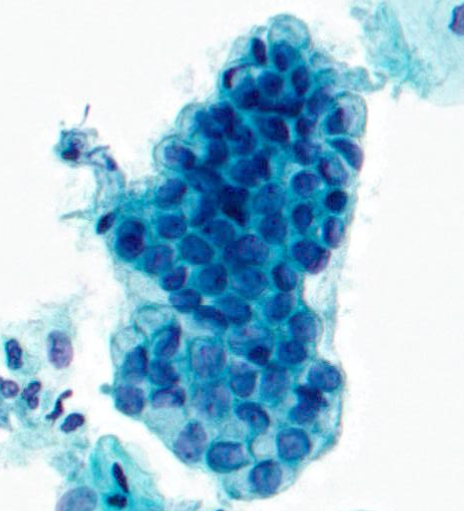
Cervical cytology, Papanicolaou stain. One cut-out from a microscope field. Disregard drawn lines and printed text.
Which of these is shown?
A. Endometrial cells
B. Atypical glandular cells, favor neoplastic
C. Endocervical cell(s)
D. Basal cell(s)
C. Endocervical cell(s)